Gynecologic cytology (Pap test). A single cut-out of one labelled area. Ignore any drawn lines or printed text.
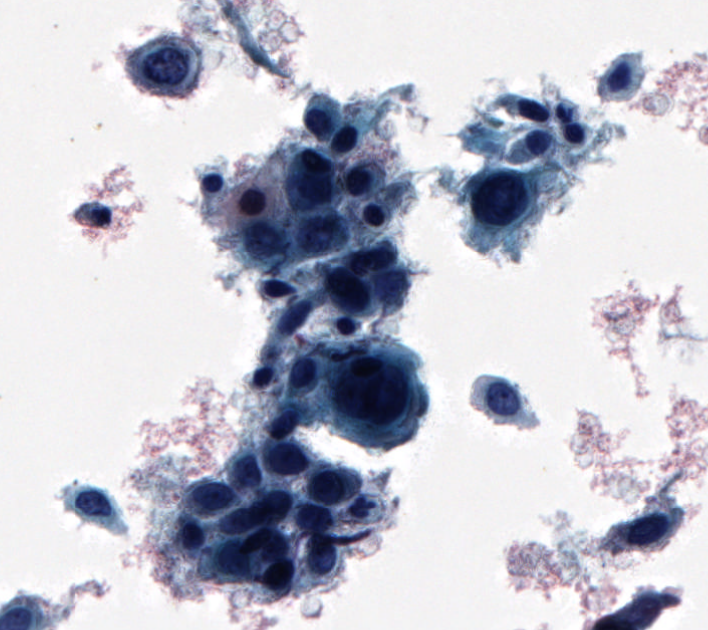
{"finding": "squamous cell carcinoma", "category": "epithelial cell abnormality, squamous"}